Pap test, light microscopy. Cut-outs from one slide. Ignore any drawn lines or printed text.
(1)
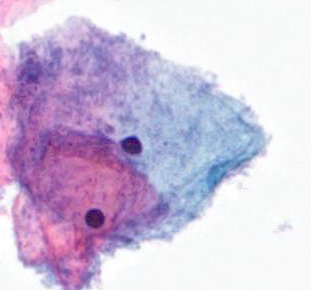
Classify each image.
Gardnerella vaginalis (shift in flora suggestive of bacterial vaginosis).
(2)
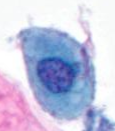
Read as parabasal cell(s).
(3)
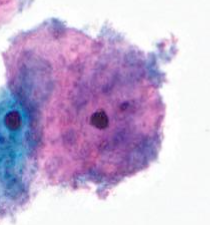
Read as Gardnerella vaginalis (shift in flora suggestive of bacterial vaginosis).